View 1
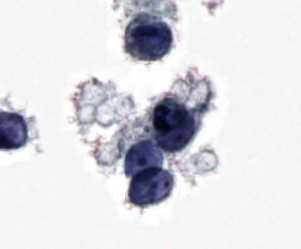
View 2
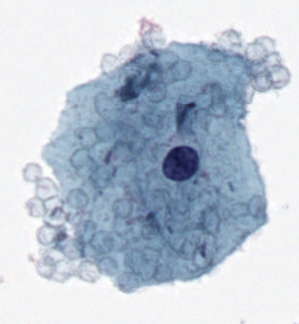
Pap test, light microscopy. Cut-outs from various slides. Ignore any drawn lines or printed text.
View 1: HSIL
View 2: intermediate squamous cell(s)